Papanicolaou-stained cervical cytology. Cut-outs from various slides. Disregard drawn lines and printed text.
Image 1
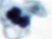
{"finding": "neutrophil(s)"}
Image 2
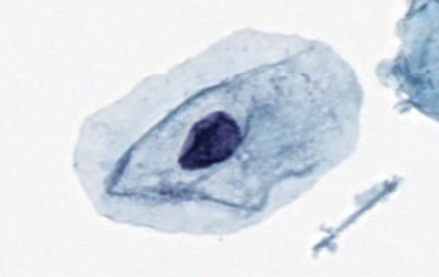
{"finding": "ASC-US", "category": "epithelial cell abnormality, squamous"}
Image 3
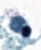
{"finding": "endocervical cell(s)", "category": "normal cellular component"}
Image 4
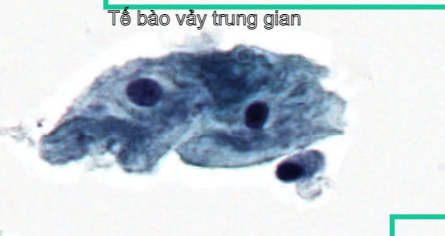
{"finding": "intermediate squamous cell(s)", "category": "normal cellular component"}
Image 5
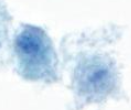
{"finding": "Trichomonas vaginalis", "category": "organism"}
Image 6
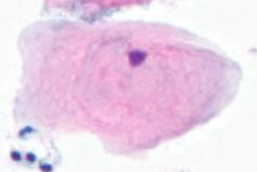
{"finding": "superficial squamous cell(s)", "category": "normal cellular component"}
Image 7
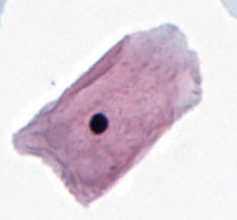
{"finding": "superficial squamous cell(s)", "category": "normal cellular component"}
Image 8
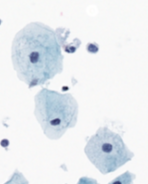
{"finding": "intermediate squamous cell(s)", "category": "normal cellular component"}